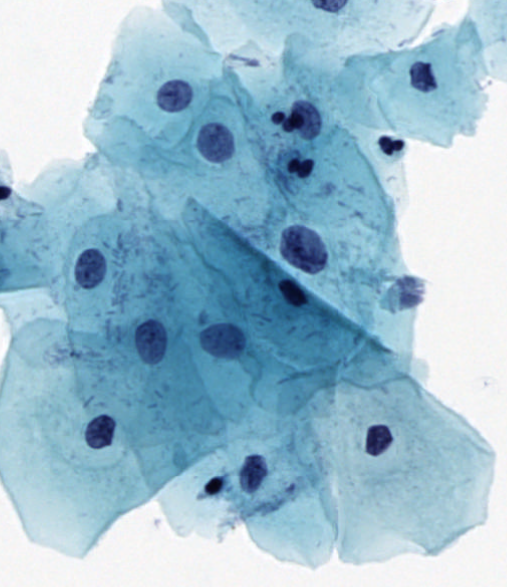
Cervical Pap test under the microscope.
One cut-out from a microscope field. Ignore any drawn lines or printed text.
The finding here is intermediate squamous cell(s).